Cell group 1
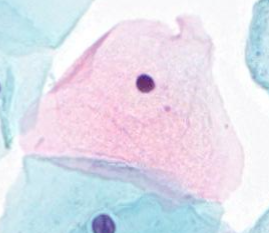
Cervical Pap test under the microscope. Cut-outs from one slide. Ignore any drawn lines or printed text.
The finding here is superficial squamous cell(s).
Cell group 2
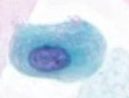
Interpretation: squamous metaplasia.
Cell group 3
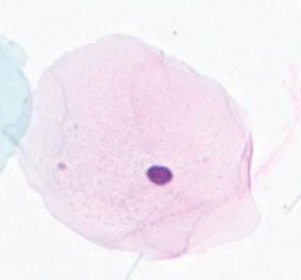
The finding here is superficial squamous cell(s).
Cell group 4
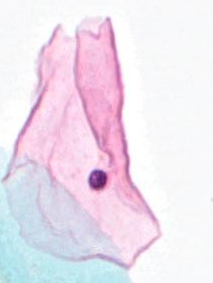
Seen here: superficial squamous cell(s) (category: normal cellular component).